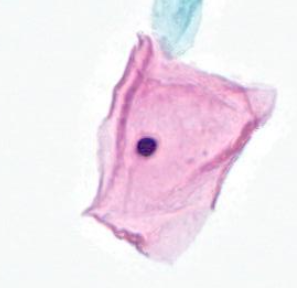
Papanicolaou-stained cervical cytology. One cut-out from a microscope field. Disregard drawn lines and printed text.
Interpretation: superficial squamous cell(s).